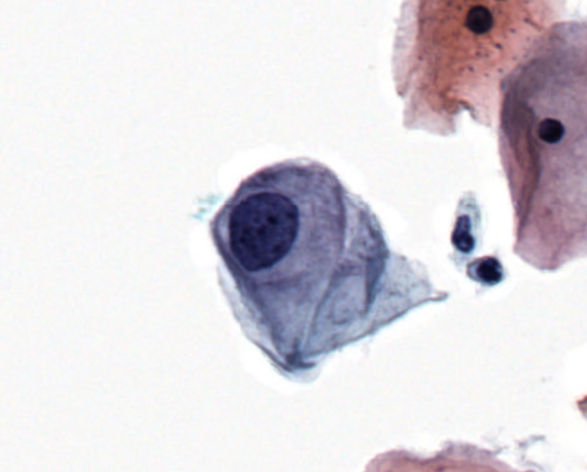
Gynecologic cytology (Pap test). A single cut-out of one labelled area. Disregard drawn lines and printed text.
The finding here is LSIL.